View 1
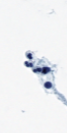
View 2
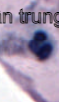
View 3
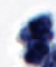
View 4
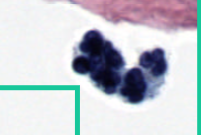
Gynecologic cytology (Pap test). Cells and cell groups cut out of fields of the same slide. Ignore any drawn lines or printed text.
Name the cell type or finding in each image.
View 1: polymorphonuclear neutrophil(s)
View 2: polymorphonuclear neutrophil(s)
View 3: polymorphonuclear neutrophil(s)
View 4: polymorphonuclear neutrophil(s)